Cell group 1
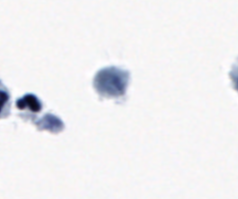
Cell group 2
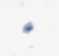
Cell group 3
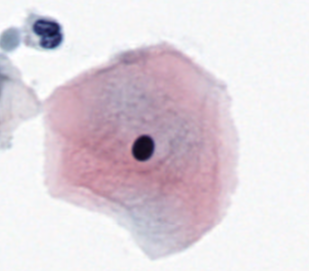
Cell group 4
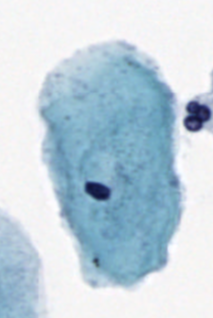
Cervical Pap test under the microscope.
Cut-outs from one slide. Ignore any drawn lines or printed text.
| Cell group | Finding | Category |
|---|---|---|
| 1 | Trichomonas vaginalis | organism |
| 2 | Trichomonas vaginalis | organism |
| 3 | superficial squamous cell(s) | normal cellular component |
| 4 | superficial squamous cell(s) | normal cellular component |